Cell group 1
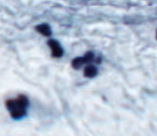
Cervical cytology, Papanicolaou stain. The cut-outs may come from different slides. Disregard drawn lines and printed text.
This shows polymorphonuclear neutrophil(s).
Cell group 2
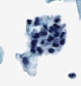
Interpretation: polymorphonuclear neutrophil(s).
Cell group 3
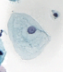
Interpretation: intermediate squamous cell(s).
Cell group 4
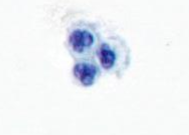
Interpretation: polymorphonuclear neutrophil(s).
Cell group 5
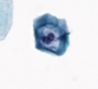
The finding here is LSIL.
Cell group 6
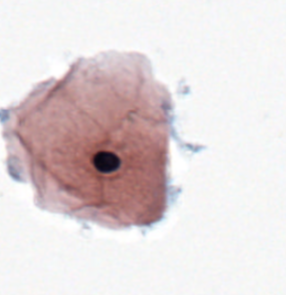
The finding here is superficial squamous cell(s).